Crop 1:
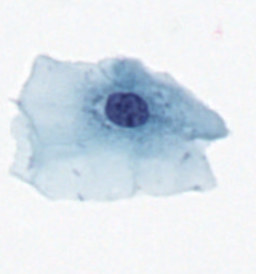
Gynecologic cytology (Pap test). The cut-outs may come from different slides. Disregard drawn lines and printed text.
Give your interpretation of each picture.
The finding here is intermediate squamous cell(s).
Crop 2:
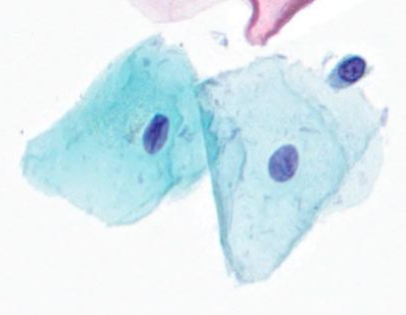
Read as intermediate squamous cell(s).
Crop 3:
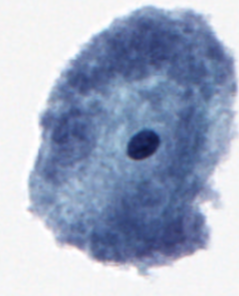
Interpretation: shift in flora suggestive of bacterial vaginosis.
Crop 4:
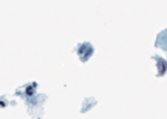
The finding here is Trichomonas vaginalis.
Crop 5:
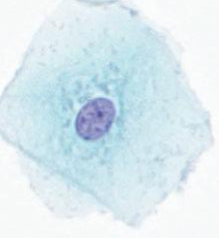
Intermediate squamous cell(s). Category: normal cellular component.
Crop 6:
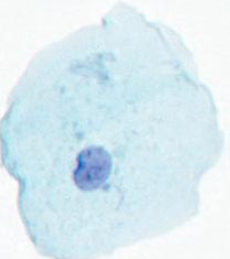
Read as intermediate squamous cell(s).